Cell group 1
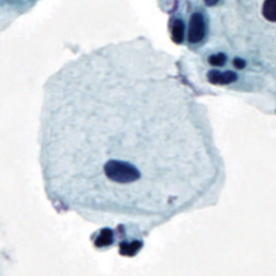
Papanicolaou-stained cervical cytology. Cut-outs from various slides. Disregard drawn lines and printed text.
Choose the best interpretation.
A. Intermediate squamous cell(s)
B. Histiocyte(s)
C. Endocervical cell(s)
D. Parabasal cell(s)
A. Intermediate squamous cell(s)
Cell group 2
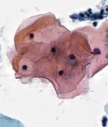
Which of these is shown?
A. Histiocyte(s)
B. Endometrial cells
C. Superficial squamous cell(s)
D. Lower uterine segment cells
C. Superficial squamous cell(s)
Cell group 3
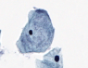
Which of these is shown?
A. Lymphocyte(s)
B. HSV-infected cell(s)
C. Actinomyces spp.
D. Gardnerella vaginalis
D. Gardnerella vaginalis